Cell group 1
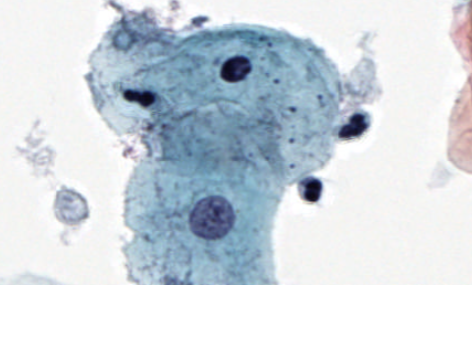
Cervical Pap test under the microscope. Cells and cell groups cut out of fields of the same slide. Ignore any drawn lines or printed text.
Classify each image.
Interpretation: intermediate squamous cell(s).
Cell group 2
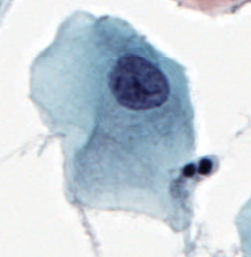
Seen here: intermediate squamous cell(s) (category: normal cellular component).
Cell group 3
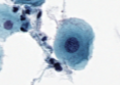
Seen here: squamous metaplasia (category: non-neoplastic finding).
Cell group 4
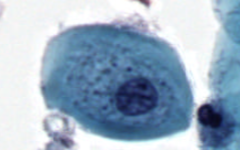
Squamous metaplasia.